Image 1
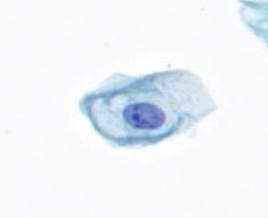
Pap test, light microscopy.
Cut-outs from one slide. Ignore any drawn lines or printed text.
{"finding": "LSIL", "category": "epithelial cell abnormality, squamous"}
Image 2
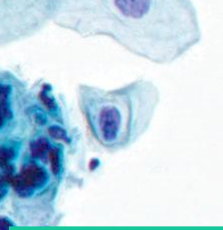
{"finding": "LSIL", "category": "epithelial cell abnormality, squamous"}
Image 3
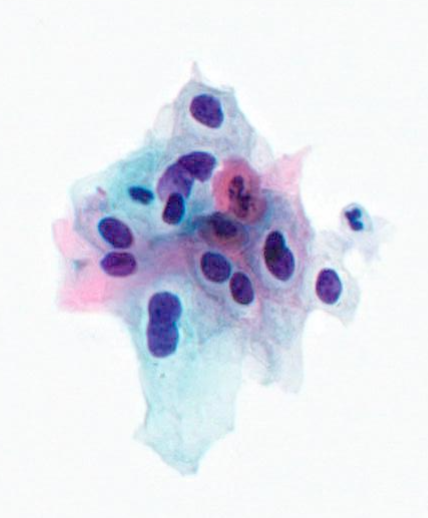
{"finding": "ASC-US", "category": "epithelial cell abnormality, squamous"}
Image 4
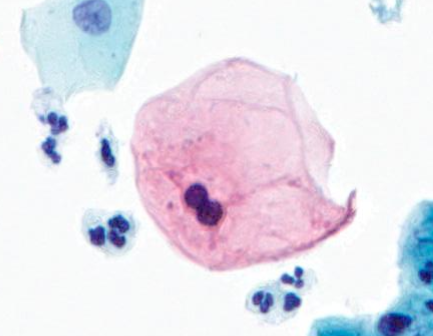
{"finding": "ASC-US", "category": "epithelial cell abnormality, squamous"}
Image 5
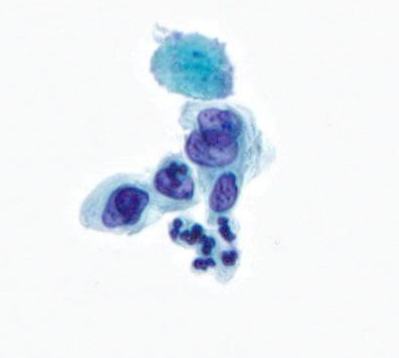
{"finding": "HSIL", "category": "epithelial cell abnormality, squamous"}
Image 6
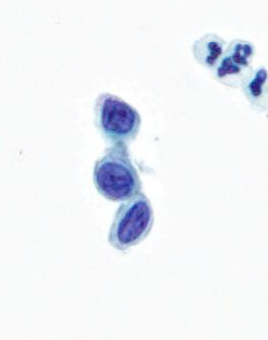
{"finding": "HSIL", "category": "epithelial cell abnormality, squamous"}
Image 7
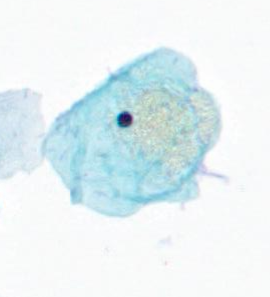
{"finding": "superficial squamous cell(s)", "category": "normal cellular component"}
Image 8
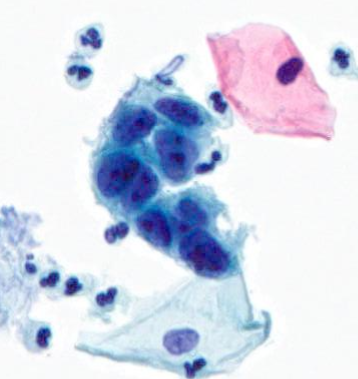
{"finding": "HSIL", "category": "epithelial cell abnormality, squamous"}